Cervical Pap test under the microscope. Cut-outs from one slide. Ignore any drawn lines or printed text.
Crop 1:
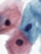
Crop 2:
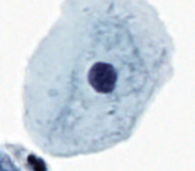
Crop 1: superficial squamous cell(s)
Crop 2: intermediate squamous cell(s)